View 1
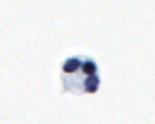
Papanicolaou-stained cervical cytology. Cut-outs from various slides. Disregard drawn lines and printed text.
Read as polymorphonuclear neutrophil(s).
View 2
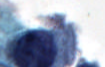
This shows atypical glandular cells, favor neoplastic.
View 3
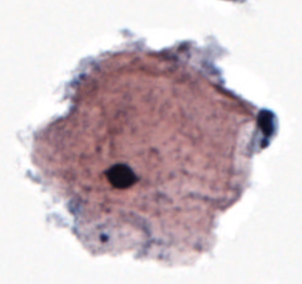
Read as superficial squamous cell(s).
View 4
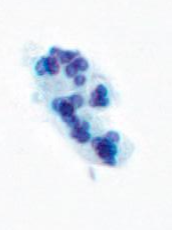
Interpretation: polymorphonuclear neutrophil(s).
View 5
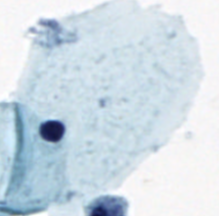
Superficial squamous cell(s). Category: normal cellular component.
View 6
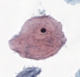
This shows superficial squamous cell(s).
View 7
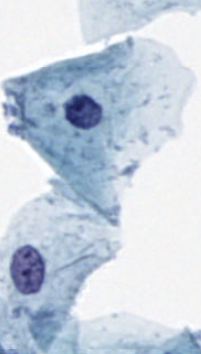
The finding here is intermediate squamous cell(s).
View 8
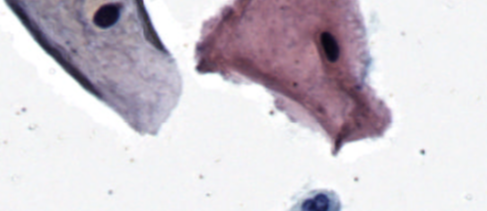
The finding here is superficial squamous cell(s).